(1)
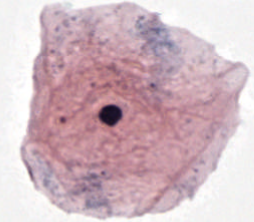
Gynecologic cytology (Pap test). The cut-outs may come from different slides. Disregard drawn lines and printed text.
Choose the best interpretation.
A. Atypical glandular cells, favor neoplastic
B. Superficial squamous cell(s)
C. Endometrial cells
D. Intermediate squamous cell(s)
B. Superficial squamous cell(s)
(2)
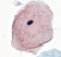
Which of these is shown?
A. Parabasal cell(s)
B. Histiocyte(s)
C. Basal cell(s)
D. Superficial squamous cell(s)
D. Superficial squamous cell(s)
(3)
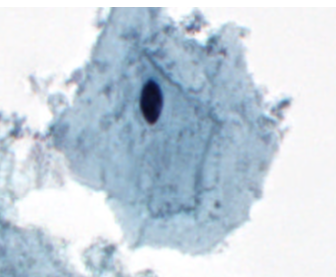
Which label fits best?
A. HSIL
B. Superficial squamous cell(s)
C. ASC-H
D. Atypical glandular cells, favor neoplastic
B. Superficial squamous cell(s)